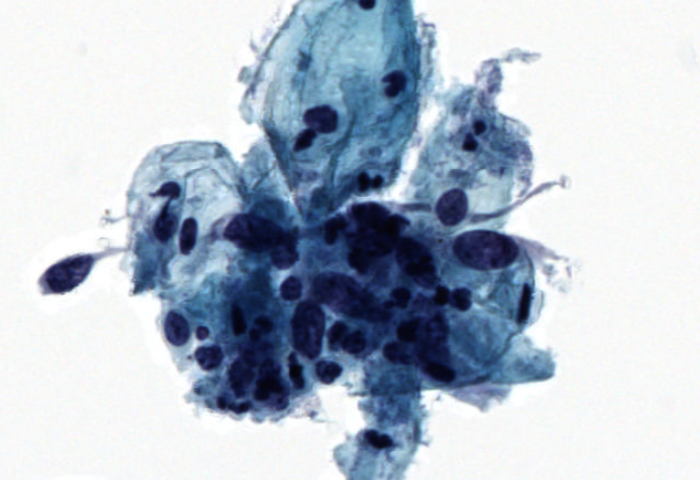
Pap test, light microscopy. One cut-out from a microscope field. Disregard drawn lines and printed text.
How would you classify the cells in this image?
Interpretation: adenocarcinoma, NOS.